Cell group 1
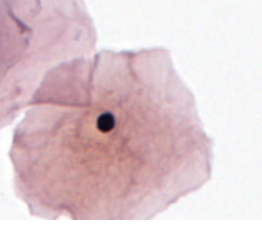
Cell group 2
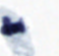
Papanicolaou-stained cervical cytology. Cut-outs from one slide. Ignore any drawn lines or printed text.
Cell group 1: superficial squamous cell(s)
Cell group 2: neutrophil(s)